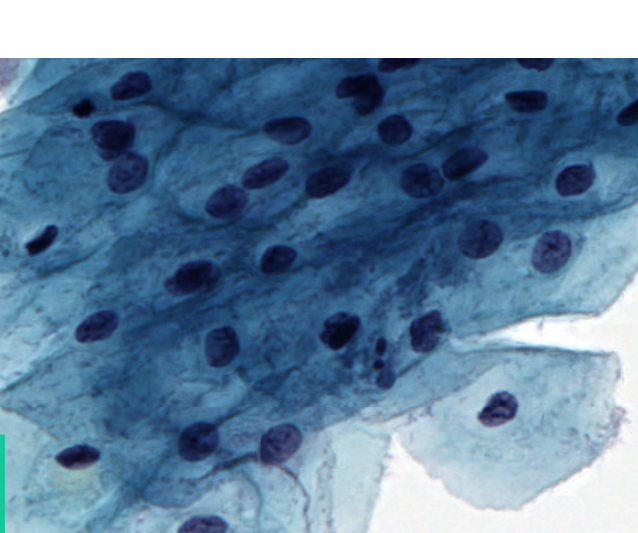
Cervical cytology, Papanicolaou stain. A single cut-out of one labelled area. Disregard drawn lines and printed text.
{"finding": "intermediate squamous cell(s)", "category": "normal cellular component"}